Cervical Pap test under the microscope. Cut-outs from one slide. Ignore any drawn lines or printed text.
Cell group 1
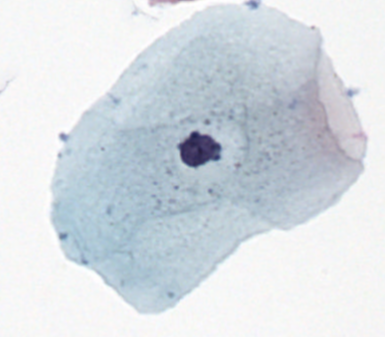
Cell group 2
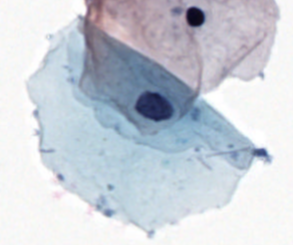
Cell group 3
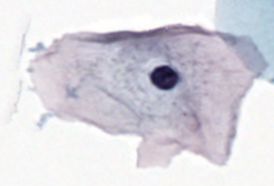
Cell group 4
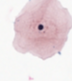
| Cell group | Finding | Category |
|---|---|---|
| 1 | superficial squamous cell(s) | normal cellular component |
| 2 | intermediate squamous cell(s) | normal cellular component |
| 3 | superficial squamous cell(s) | normal cellular component |
| 4 | superficial squamous cell(s) | normal cellular component |